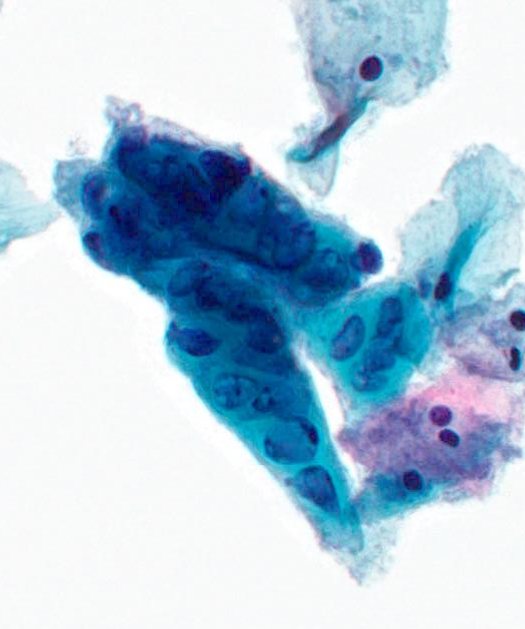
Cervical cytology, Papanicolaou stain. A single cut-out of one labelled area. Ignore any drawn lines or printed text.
Read as HSV-infected cell(s).